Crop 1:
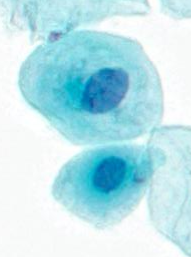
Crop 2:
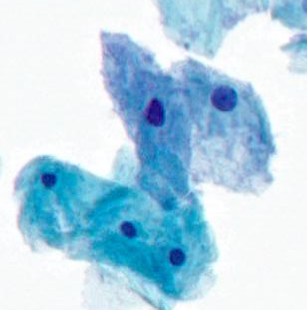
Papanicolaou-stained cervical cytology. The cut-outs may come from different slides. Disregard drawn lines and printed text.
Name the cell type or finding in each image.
Crop 1: squamous metaplasia
Crop 2: Gardnerella vaginalis (shift in flora suggestive of bacterial vaginosis)